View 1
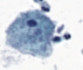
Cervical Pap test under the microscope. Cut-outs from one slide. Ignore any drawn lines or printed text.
Finding: shift in flora suggestive of bacterial vaginosis
Category: organism
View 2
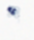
Finding: polymorphonuclear neutrophil(s)
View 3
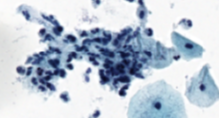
Finding: polymorphonuclear neutrophil(s)
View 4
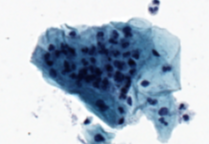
Finding: polymorphonuclear neutrophil(s)
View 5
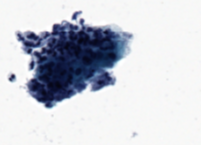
Finding: polymorphonuclear neutrophil(s)
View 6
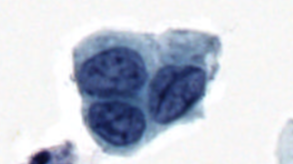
Finding: high-grade squamous intraepithelial lesion (HSIL)
Category: epithelial cell abnormality, squamous